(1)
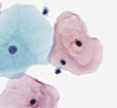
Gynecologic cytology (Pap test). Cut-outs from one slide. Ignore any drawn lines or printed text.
Finding: superficial squamous cell(s)
Category: normal cellular component
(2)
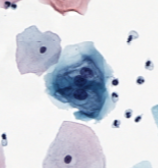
Finding: LSIL
Category: epithelial cell abnormality, squamous
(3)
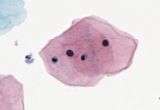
Finding: superficial squamous cell(s)
Category: normal cellular component
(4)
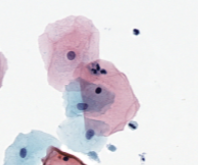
Finding: superficial squamous cell(s)
Category: normal cellular component